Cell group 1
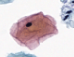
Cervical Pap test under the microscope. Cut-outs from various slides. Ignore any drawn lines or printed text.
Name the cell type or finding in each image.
The finding here is superficial squamous cell(s).
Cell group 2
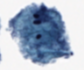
Read as Gardnerella vaginalis.
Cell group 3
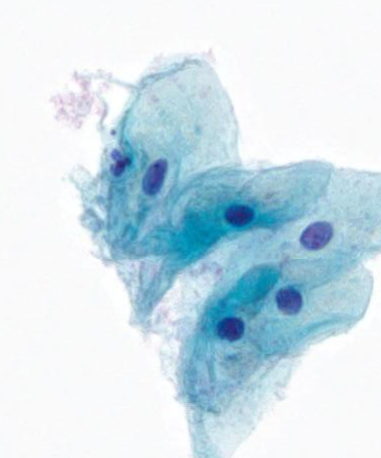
Read as intermediate squamous cell(s).
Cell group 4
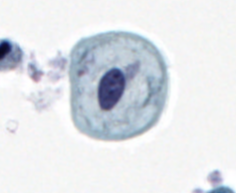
Parabasal cell(s).
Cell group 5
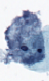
Gardnerella vaginalis.